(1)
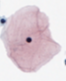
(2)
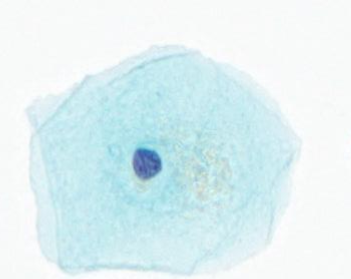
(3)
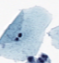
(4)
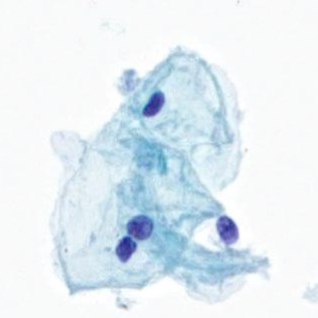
Pap test, light microscopy.
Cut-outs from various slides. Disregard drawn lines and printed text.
Image 1: superficial squamous cell(s)
Image 2: intermediate squamous cell(s)
Image 3: superficial squamous cell(s)
Image 4: intermediate squamous cell(s)